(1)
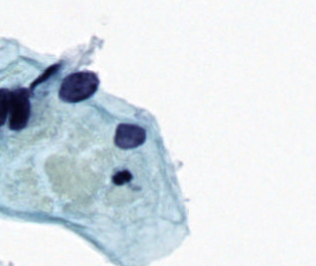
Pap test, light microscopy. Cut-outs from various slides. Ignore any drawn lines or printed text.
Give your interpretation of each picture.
Read as intermediate squamous cell(s).
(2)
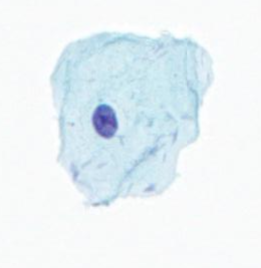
Read as intermediate squamous cell(s).
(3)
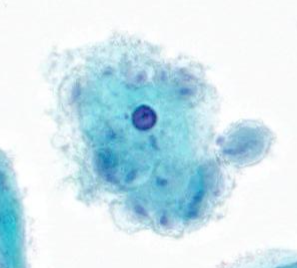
Interpretation: Trichomonas vaginalis.
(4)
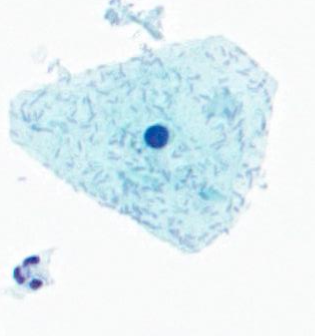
Read as superficial squamous cell(s).